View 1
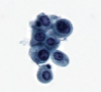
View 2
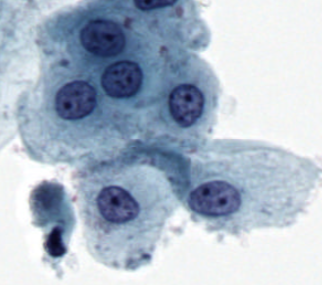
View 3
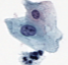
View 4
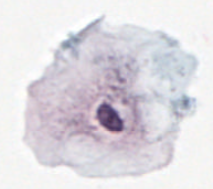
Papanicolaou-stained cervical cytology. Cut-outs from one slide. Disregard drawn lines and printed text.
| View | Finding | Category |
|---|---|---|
| 1 | parabasal cell(s) | normal cellular component |
| 2 | squamous cell(s) with repair | non-neoplastic finding |
| 3 | squamous cell(s) with repair | non-neoplastic finding |
| 4 | intermediate squamous cell(s) | normal cellular component |